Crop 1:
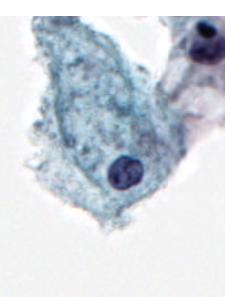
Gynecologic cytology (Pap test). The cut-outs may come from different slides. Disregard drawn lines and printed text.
This shows intermediate squamous cell(s).
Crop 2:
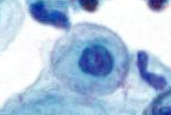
The finding here is atypical squamous cells, cannot exclude HSIL (ASC-H).
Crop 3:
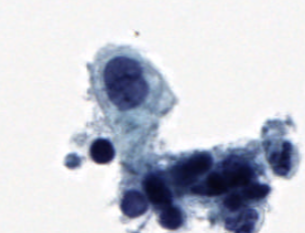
This shows ASC-US.
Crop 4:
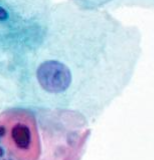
Interpretation: intermediate squamous cell(s).
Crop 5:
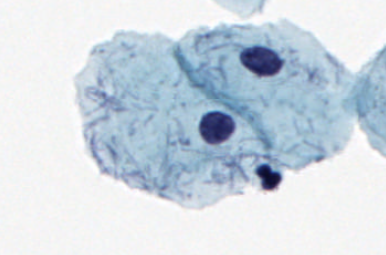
Read as intermediate squamous cell(s).
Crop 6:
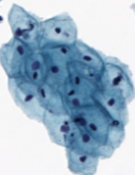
The finding here is intermediate squamous cell(s).
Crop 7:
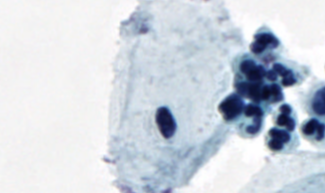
Superficial squamous cell(s).
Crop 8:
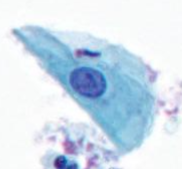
Interpretation: ASC-US.